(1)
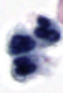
Papanicolaou-stained cervical cytology.
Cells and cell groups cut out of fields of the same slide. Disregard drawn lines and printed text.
Polymorphonuclear neutrophil(s).
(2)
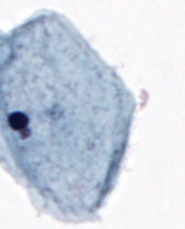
This shows superficial squamous cell(s).
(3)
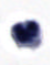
Read as polymorphonuclear neutrophil(s).
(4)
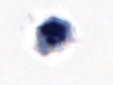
This shows polymorphonuclear neutrophil(s).